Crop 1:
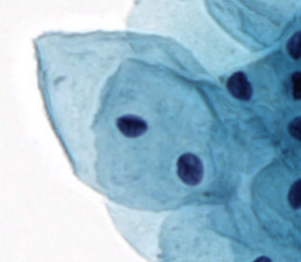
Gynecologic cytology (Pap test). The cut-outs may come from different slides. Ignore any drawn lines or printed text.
Intermediate squamous cell(s).
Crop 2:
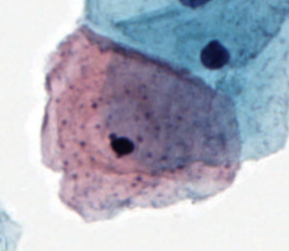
The finding here is superficial squamous cell(s).
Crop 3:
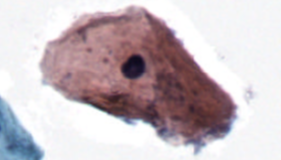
Superficial squamous cell(s). Category: normal cellular component.
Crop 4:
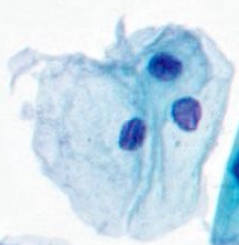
Seen here: intermediate squamous cell(s) (category: normal cellular component).
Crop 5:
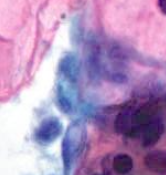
Read as Trichomonas vaginalis.
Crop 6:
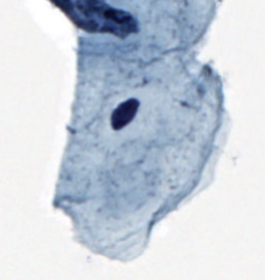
Superficial squamous cell(s). Category: normal cellular component.
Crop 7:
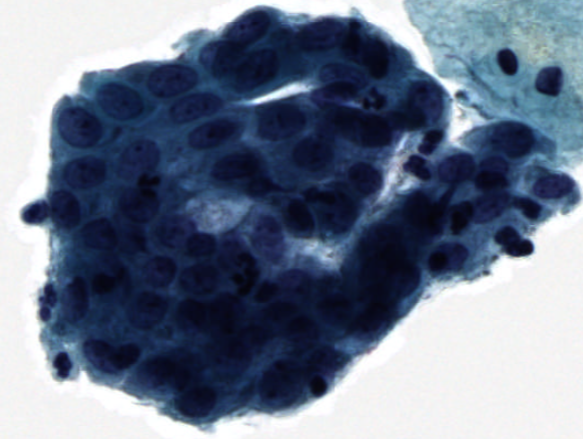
Squamous metaplasia. Category: non-neoplastic finding.
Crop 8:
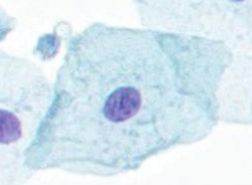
The finding here is intermediate squamous cell(s).